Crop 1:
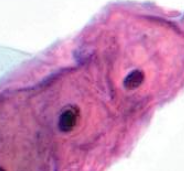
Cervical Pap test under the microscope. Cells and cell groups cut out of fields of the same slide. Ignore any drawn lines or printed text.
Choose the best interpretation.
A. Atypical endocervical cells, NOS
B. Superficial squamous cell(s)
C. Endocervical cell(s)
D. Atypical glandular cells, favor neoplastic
B. Superficial squamous cell(s)
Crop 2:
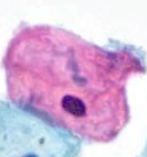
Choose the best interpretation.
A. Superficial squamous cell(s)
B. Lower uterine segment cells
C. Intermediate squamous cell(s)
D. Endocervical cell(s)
A. Superficial squamous cell(s)
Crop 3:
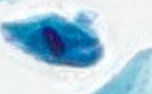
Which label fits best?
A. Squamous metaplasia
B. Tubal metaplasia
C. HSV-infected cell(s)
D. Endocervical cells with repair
A. Squamous metaplasia